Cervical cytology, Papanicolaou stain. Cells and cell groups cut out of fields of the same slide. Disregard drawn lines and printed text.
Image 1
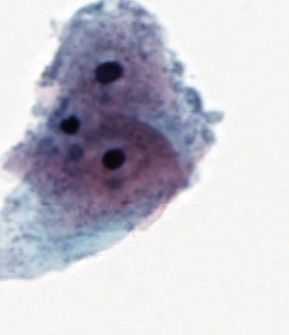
Gardnerella vaginalis. Category: organism.
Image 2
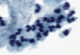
This shows polymorphonuclear neutrophil(s).
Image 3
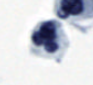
Interpretation: polymorphonuclear neutrophil(s).
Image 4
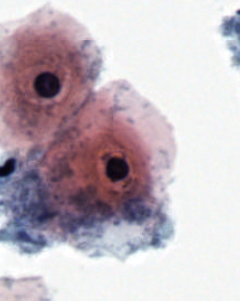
Gardnerella vaginalis. Category: organism.
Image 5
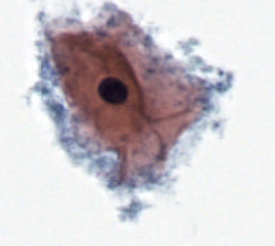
This shows Gardnerella vaginalis.
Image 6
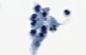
Interpretation: polymorphonuclear neutrophil(s).
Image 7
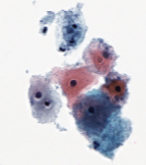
Gardnerella vaginalis.
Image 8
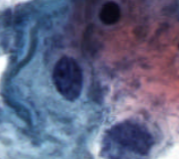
Intermediate squamous cell(s).